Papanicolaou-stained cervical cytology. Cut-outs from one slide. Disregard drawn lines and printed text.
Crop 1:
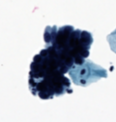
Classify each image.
Read as atypical glandular cells, favor neoplastic (AGC-FN).
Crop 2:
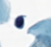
ASC-H.
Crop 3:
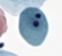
Squamous metaplasia. Category: non-neoplastic finding.
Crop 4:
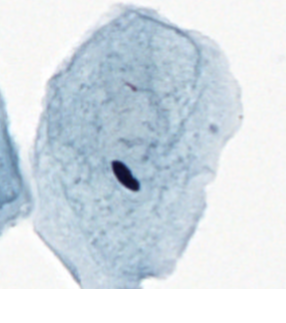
Read as superficial squamous cell(s).
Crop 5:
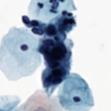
This shows adenocarcinoma in situ (AIS).
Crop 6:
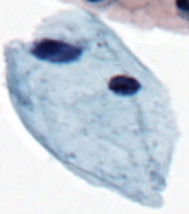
The finding here is intermediate squamous cell(s).
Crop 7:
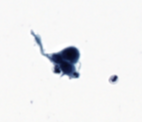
Interpretation: atypical glandular cells, favor neoplastic (AGC-FN).
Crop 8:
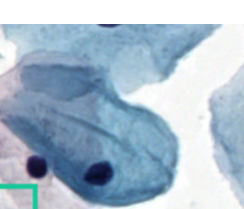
Read as intermediate squamous cell(s).